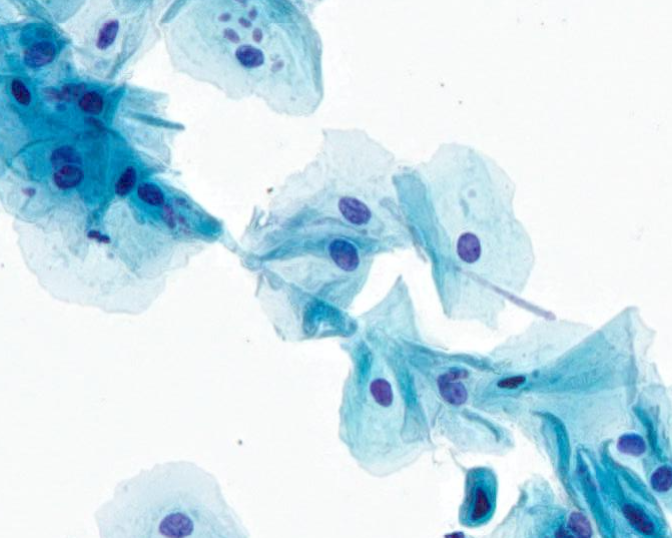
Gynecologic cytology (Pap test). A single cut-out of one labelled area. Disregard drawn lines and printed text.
{"finding": "Candida spp.", "category": "organism"}